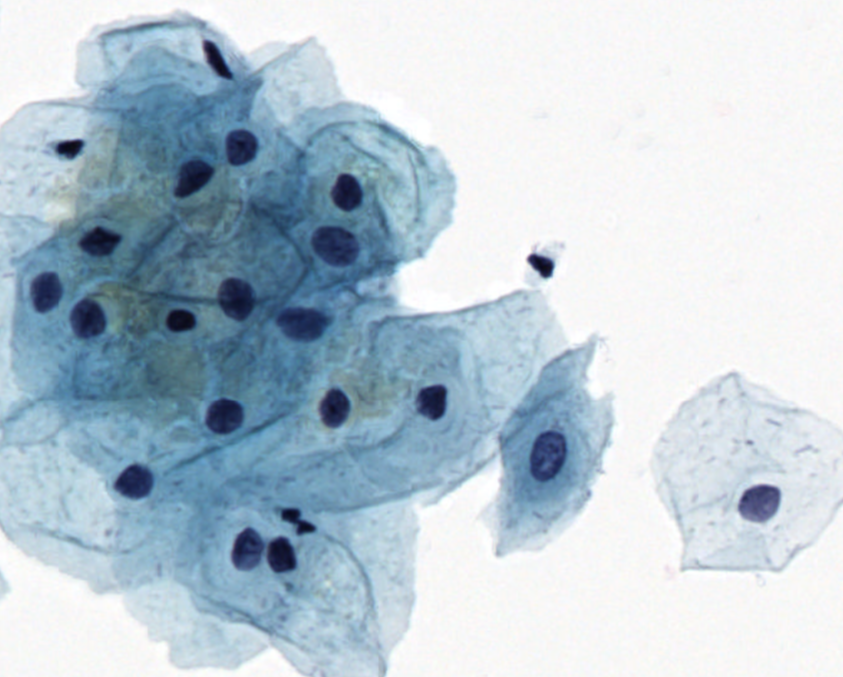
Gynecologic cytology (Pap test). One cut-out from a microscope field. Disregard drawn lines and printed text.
Intermediate squamous cell(s).